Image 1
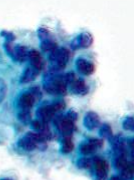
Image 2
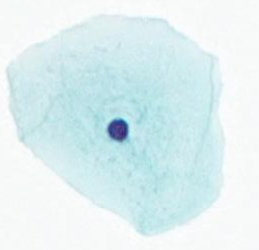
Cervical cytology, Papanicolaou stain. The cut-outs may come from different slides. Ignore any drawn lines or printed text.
Image 1: neutrophil(s)
Image 2: superficial squamous cell(s)